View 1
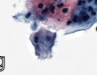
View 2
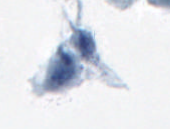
Pap test, light microscopy.
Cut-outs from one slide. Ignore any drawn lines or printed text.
View 1: Trichomonas vaginalis
View 2: Trichomonas vaginalis